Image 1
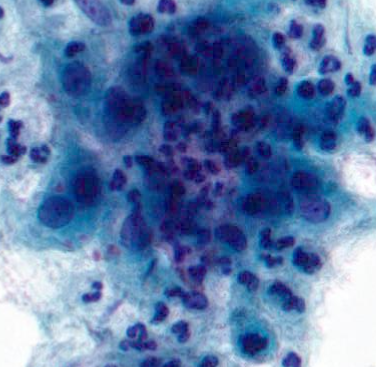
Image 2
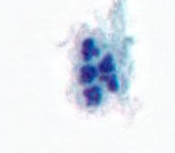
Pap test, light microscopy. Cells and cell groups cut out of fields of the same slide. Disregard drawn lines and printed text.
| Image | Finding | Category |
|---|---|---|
| 1 | ASC-H | epithelial cell abnormality, squamous |
| 2 | polymorphonuclear neutrophil(s) | - |